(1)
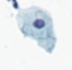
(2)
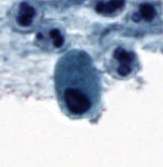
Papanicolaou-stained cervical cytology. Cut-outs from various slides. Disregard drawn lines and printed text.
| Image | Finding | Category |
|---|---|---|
| 1 | intermediate squamous cell(s) | normal cellular component |
| 2 | parabasal cell(s) | normal cellular component |